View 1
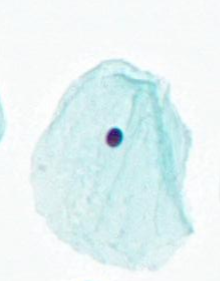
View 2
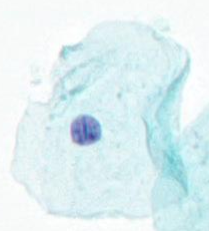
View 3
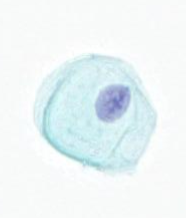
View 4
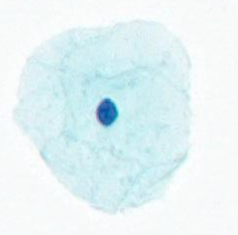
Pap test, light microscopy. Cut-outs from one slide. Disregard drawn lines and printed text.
View 1: superficial squamous cell(s)
View 2: intermediate squamous cell(s)
View 3: parabasal cell(s)
View 4: superficial squamous cell(s)